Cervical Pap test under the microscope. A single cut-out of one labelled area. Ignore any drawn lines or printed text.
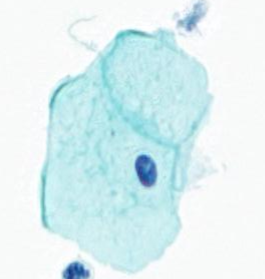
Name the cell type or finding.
Intermediate squamous cell(s).